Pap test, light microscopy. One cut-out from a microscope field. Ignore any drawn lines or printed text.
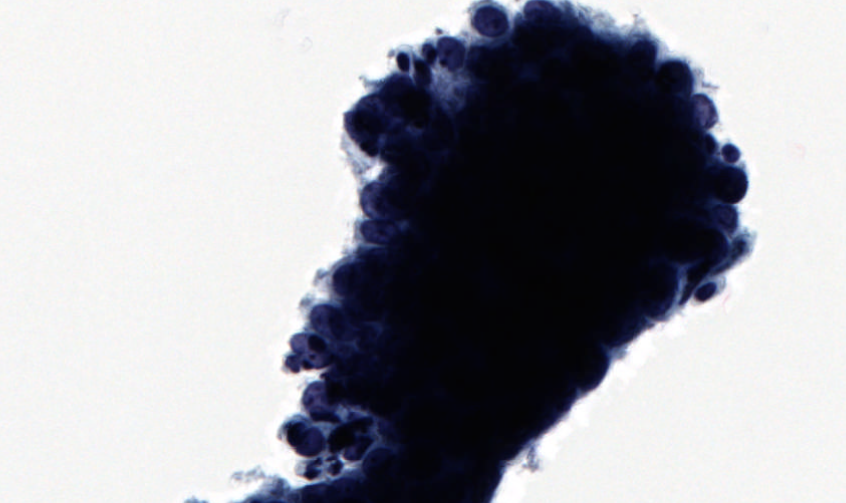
Seen here: ASC-H (category: epithelial cell abnormality, squamous).